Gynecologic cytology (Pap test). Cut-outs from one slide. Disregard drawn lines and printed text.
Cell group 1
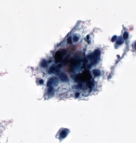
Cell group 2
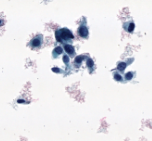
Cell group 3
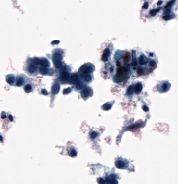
Cell group 1: atypical squamous cells, cannot exclude HSIL (ASC-H)
Cell group 2: high-grade squamous intraepithelial lesion (HSIL)
Cell group 3: atypical squamous cells, cannot exclude HSIL (ASC-H)